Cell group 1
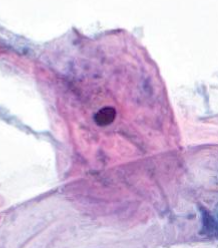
Papanicolaou-stained cervical cytology.
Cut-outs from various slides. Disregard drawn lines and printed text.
Superficial squamous cell(s).
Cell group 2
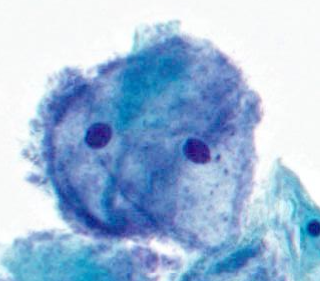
The finding here is shift in flora suggestive of bacterial vaginosis.
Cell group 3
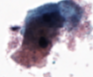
Shift in flora suggestive of bacterial vaginosis. Category: organism.
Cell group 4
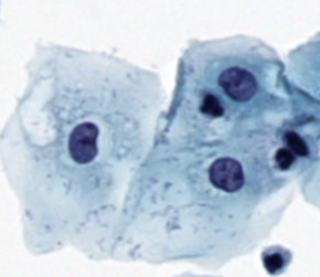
Interpretation: intermediate squamous cell(s).
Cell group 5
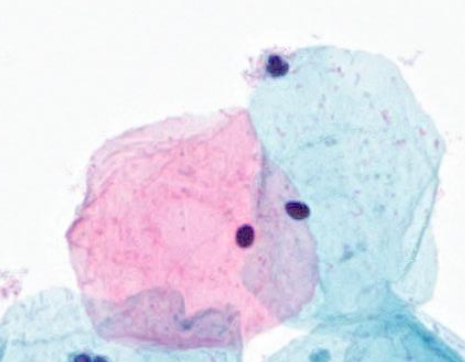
This shows superficial squamous cell(s).
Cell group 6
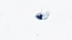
Neutrophil(s).
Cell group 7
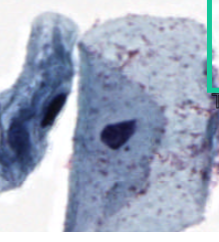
Intermediate squamous cell(s).
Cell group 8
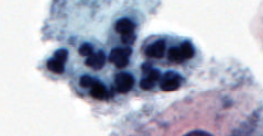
Neutrophil(s).